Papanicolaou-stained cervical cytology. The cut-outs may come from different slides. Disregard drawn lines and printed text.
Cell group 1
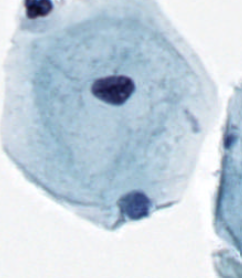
This shows intermediate squamous cell(s).
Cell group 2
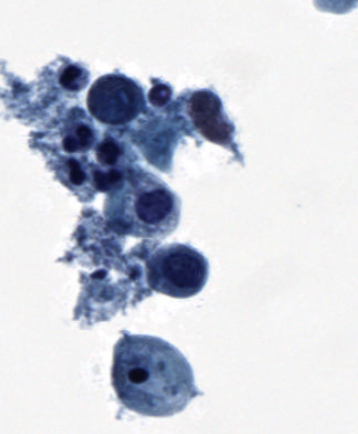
The finding here is parabasal cell(s).
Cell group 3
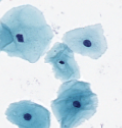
Interpretation: intermediate squamous cell(s).
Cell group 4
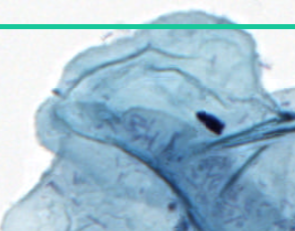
Interpretation: superficial squamous cell(s).
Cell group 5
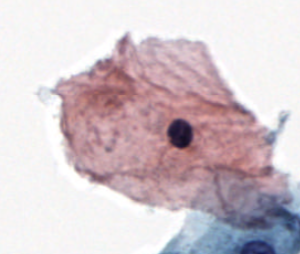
Superficial squamous cell(s).